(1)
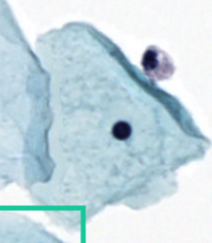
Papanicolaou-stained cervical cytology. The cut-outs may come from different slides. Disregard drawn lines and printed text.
Read as superficial squamous cell(s).
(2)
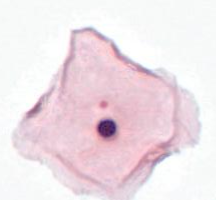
Interpretation: superficial squamous cell(s).
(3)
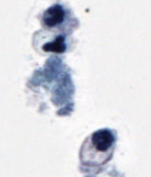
Neutrophil(s).
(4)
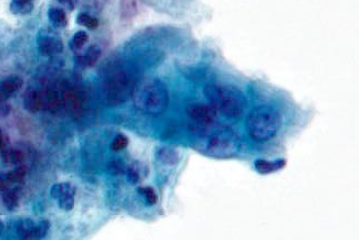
Squamous metaplasia. Category: non-neoplastic finding.